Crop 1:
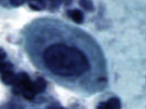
Gynecologic cytology (Pap test).
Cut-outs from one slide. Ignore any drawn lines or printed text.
Finding: parabasal cell(s)
Category: normal cellular component
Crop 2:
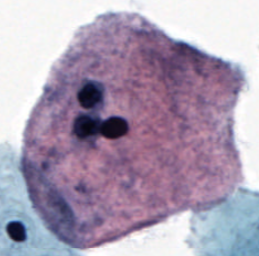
Finding: shift in flora suggestive of bacterial vaginosis
Category: organism
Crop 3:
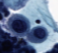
Finding: ASC-H
Category: epithelial cell abnormality, squamous
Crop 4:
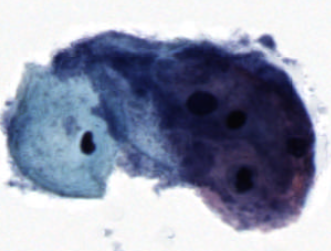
Finding: shift in flora suggestive of bacterial vaginosis
Category: organism
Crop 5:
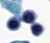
Finding: basal cell(s)
Category: normal cellular component